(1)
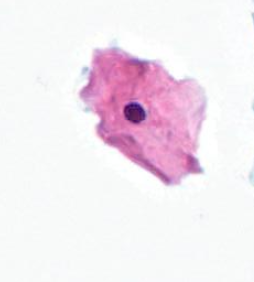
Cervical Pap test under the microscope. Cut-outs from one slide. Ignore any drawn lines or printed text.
Interpretation: superficial squamous cell(s).
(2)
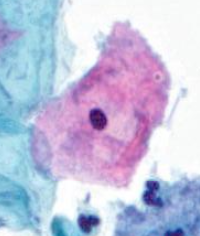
Read as superficial squamous cell(s).
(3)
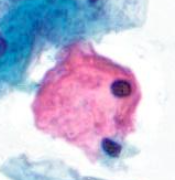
Read as superficial squamous cell(s).
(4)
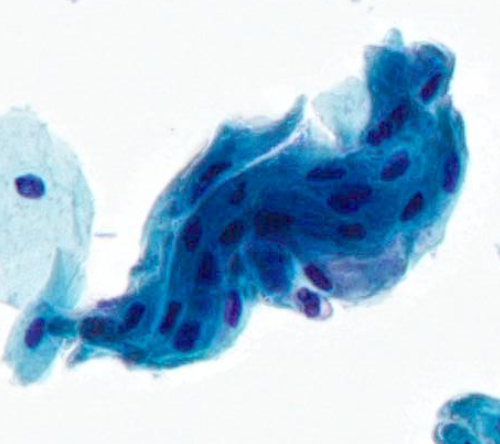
Seen here: squamous metaplasia (category: non-neoplastic finding).
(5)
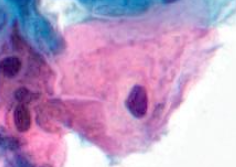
Superficial squamous cell(s).
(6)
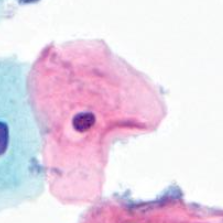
Interpretation: superficial squamous cell(s).
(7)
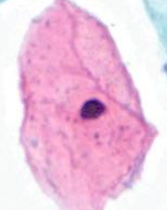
Interpretation: superficial squamous cell(s).
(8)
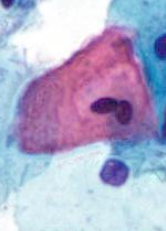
Seen here: superficial squamous cell(s) (category: normal cellular component).